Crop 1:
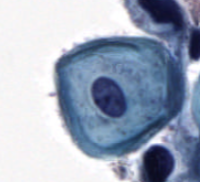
Papanicolaou-stained cervical cytology.
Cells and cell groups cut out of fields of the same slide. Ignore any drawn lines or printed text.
The finding here is ASC-US.
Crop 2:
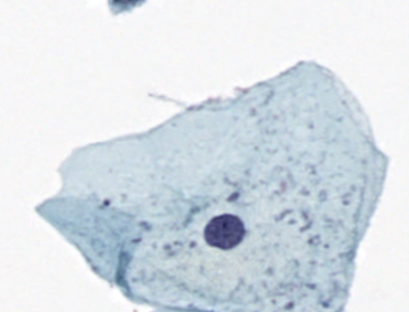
Intermediate squamous cell(s).